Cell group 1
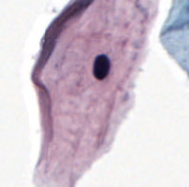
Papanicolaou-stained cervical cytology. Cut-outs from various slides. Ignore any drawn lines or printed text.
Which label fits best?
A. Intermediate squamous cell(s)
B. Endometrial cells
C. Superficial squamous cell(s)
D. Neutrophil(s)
C. Superficial squamous cell(s)
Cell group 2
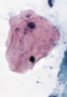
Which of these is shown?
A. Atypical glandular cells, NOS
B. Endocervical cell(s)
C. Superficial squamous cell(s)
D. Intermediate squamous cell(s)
C. Superficial squamous cell(s)